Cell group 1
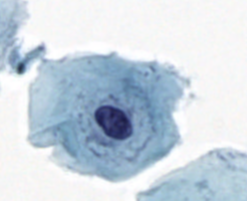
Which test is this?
Gynecologic cytology (Pap test).
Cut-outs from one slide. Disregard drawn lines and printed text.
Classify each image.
This shows squamous metaplasia.
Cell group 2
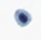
This shows squamous metaplasia.
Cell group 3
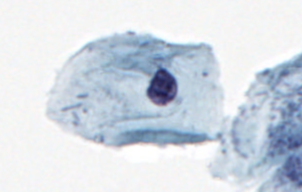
Read as intermediate squamous cell(s).
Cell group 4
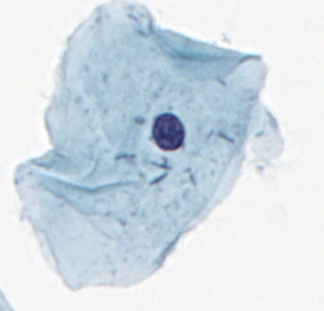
This shows intermediate squamous cell(s).
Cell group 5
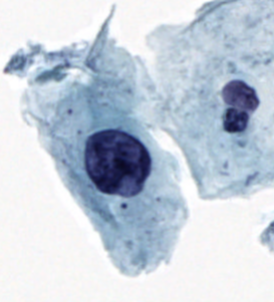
LSIL.